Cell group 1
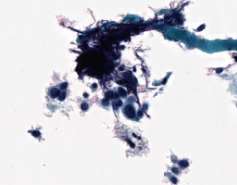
Papanicolaou-stained cervical cytology.
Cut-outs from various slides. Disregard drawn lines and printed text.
Squamous cell carcinoma. Category: epithelial cell abnormality, squamous.
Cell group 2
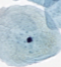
Seen here: superficial squamous cell(s) (category: normal cellular component).
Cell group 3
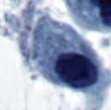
Endocervical glandular cell(s). Category: normal cellular component.